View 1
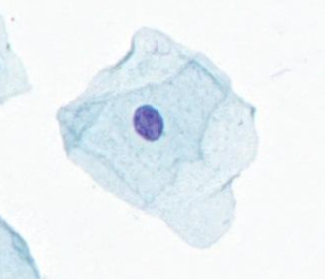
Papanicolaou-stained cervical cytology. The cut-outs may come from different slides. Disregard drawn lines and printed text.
{"finding": "intermediate squamous cell(s)", "category": "normal cellular component"}
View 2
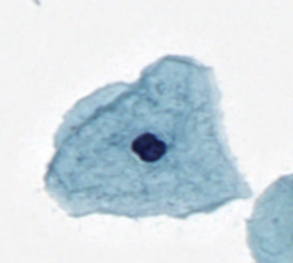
{"finding": "intermediate squamous cell(s)", "category": "normal cellular component"}
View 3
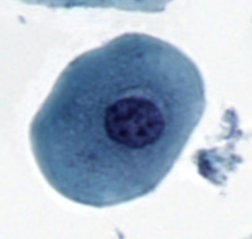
{"finding": "ASC-US", "category": "epithelial cell abnormality, squamous"}
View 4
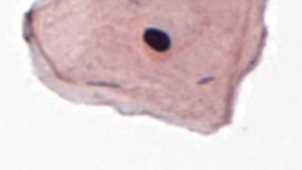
{"finding": "superficial squamous cell(s)", "category": "normal cellular component"}
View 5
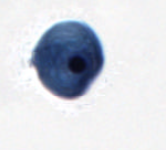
{"finding": "parabasal cell(s)", "category": "normal cellular component"}